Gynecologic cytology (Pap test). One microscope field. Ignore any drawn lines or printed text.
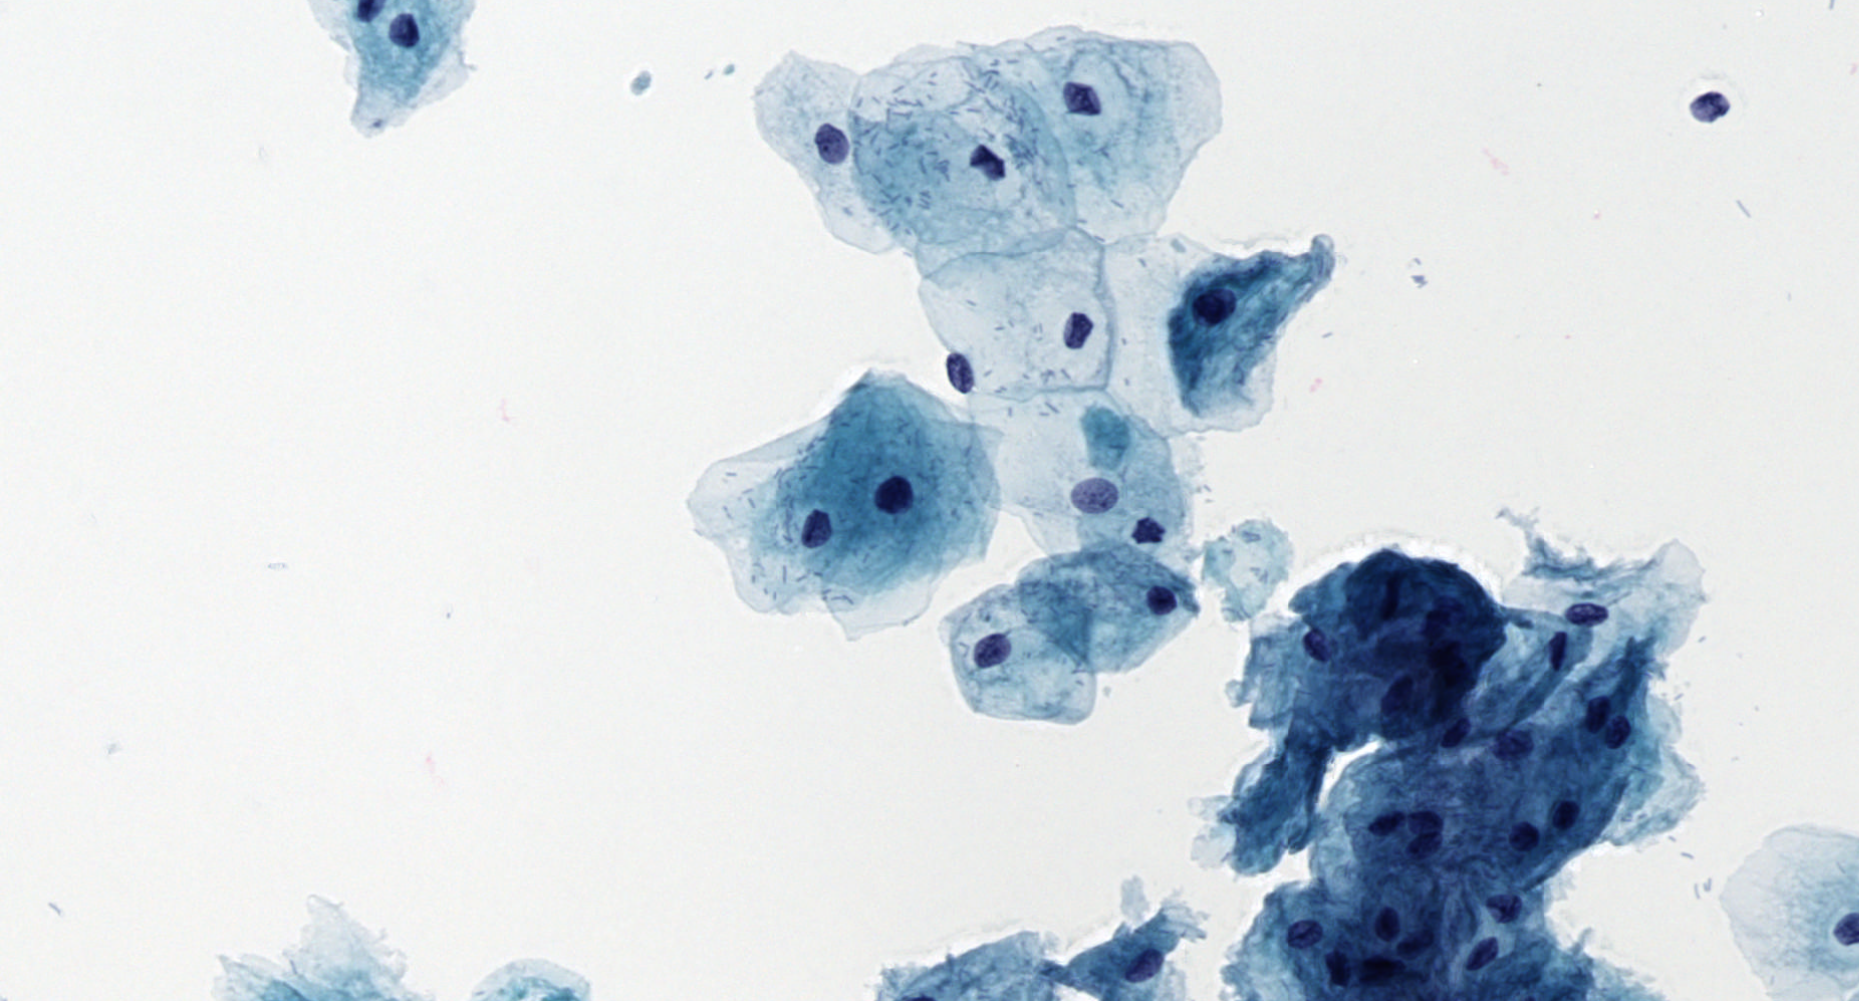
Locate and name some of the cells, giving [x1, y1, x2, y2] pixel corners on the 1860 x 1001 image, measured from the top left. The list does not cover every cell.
Intermediate squamous cell(s) at [660, 6, 1314, 728]